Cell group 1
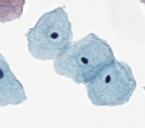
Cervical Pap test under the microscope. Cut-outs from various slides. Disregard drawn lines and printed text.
Finding: intermediate squamous cell(s)
Category: normal cellular component
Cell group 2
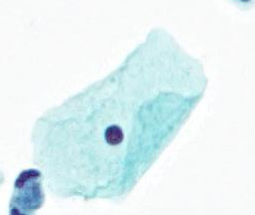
Finding: superficial squamous cell(s)
Category: normal cellular component